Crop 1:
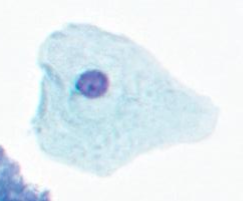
Cervical cytology, Papanicolaou stain.
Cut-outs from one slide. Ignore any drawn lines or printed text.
Finding: intermediate squamous cell(s)
Category: normal cellular component
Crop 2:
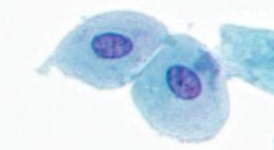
Finding: squamous metaplasia
Category: non-neoplastic finding
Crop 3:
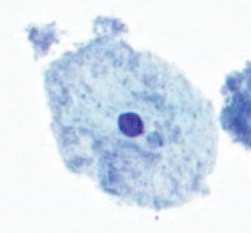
Finding: shift in flora suggestive of bacterial vaginosis
Category: organism
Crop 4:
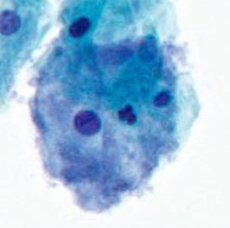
Finding: shift in flora suggestive of bacterial vaginosis
Category: organism
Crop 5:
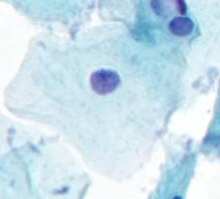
Finding: intermediate squamous cell(s)
Category: normal cellular component
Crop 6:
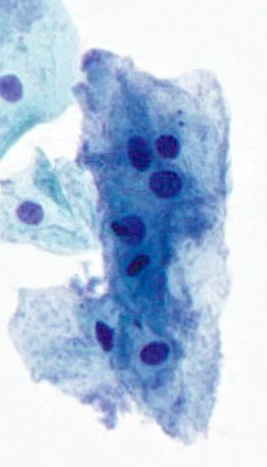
Finding: shift in flora suggestive of bacterial vaginosis
Category: organism
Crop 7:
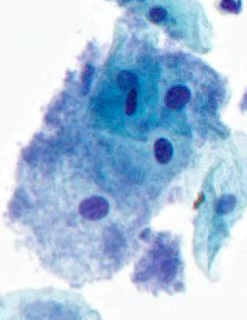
Finding: shift in flora suggestive of bacterial vaginosis
Category: organism
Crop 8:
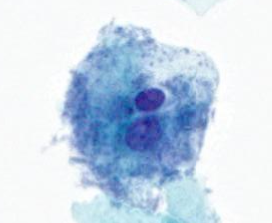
Finding: shift in flora suggestive of bacterial vaginosis
Category: organism